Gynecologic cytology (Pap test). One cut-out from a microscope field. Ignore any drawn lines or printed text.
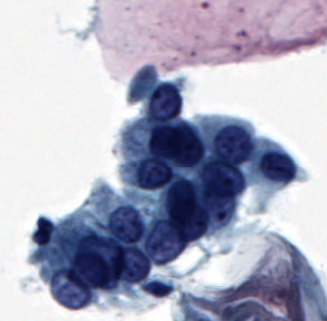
The finding here is endocervical cell(s).